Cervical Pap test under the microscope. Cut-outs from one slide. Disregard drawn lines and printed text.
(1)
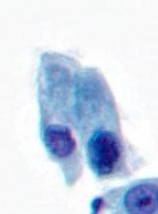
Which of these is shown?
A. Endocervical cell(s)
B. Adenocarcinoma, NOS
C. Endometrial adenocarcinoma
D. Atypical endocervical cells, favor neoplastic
A. Endocervical cell(s)
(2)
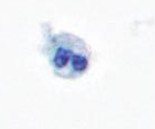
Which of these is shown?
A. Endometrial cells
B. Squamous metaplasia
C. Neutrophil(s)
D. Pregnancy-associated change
C. Neutrophil(s)
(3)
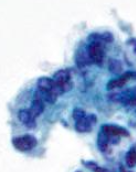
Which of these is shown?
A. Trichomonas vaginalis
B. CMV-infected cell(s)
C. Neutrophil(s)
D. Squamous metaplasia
C. Neutrophil(s)